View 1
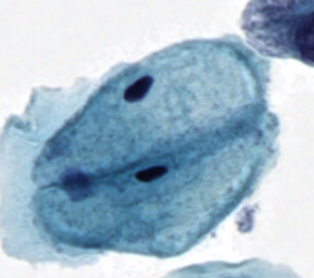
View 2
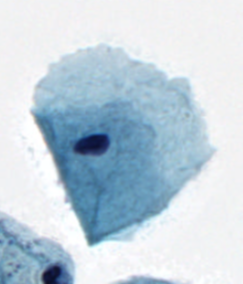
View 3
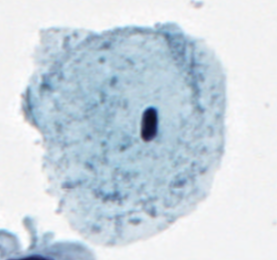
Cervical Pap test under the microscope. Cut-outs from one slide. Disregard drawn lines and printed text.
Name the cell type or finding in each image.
View 1: superficial squamous cell(s)
View 2: superficial squamous cell(s)
View 3: superficial squamous cell(s)